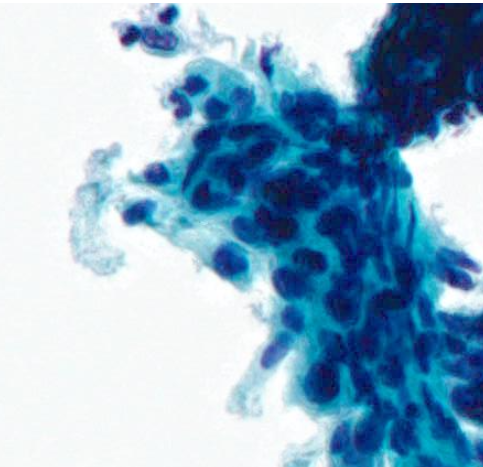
Cervical cytology, Papanicolaou stain.
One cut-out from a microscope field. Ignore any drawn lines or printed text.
Interpretation: squamous metaplasia.